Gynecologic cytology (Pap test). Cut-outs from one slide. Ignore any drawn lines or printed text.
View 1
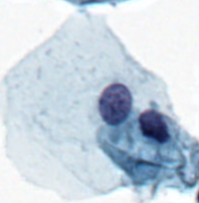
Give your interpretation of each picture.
Read as intermediate squamous cell(s).
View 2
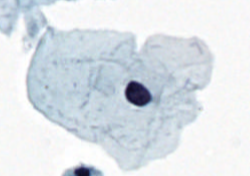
Superficial squamous cell(s).
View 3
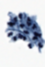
Read as neutrophil(s).
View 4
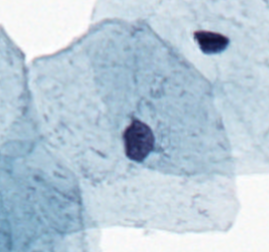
The finding here is intermediate squamous cell(s).
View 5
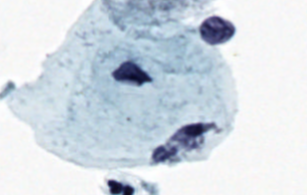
This shows intermediate squamous cell(s).
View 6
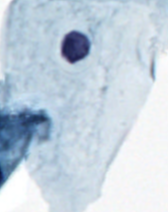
Intermediate squamous cell(s).
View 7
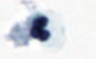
The finding here is neutrophil(s).
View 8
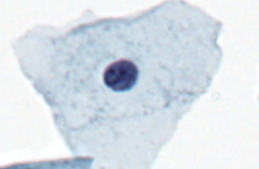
The finding here is intermediate squamous cell(s).